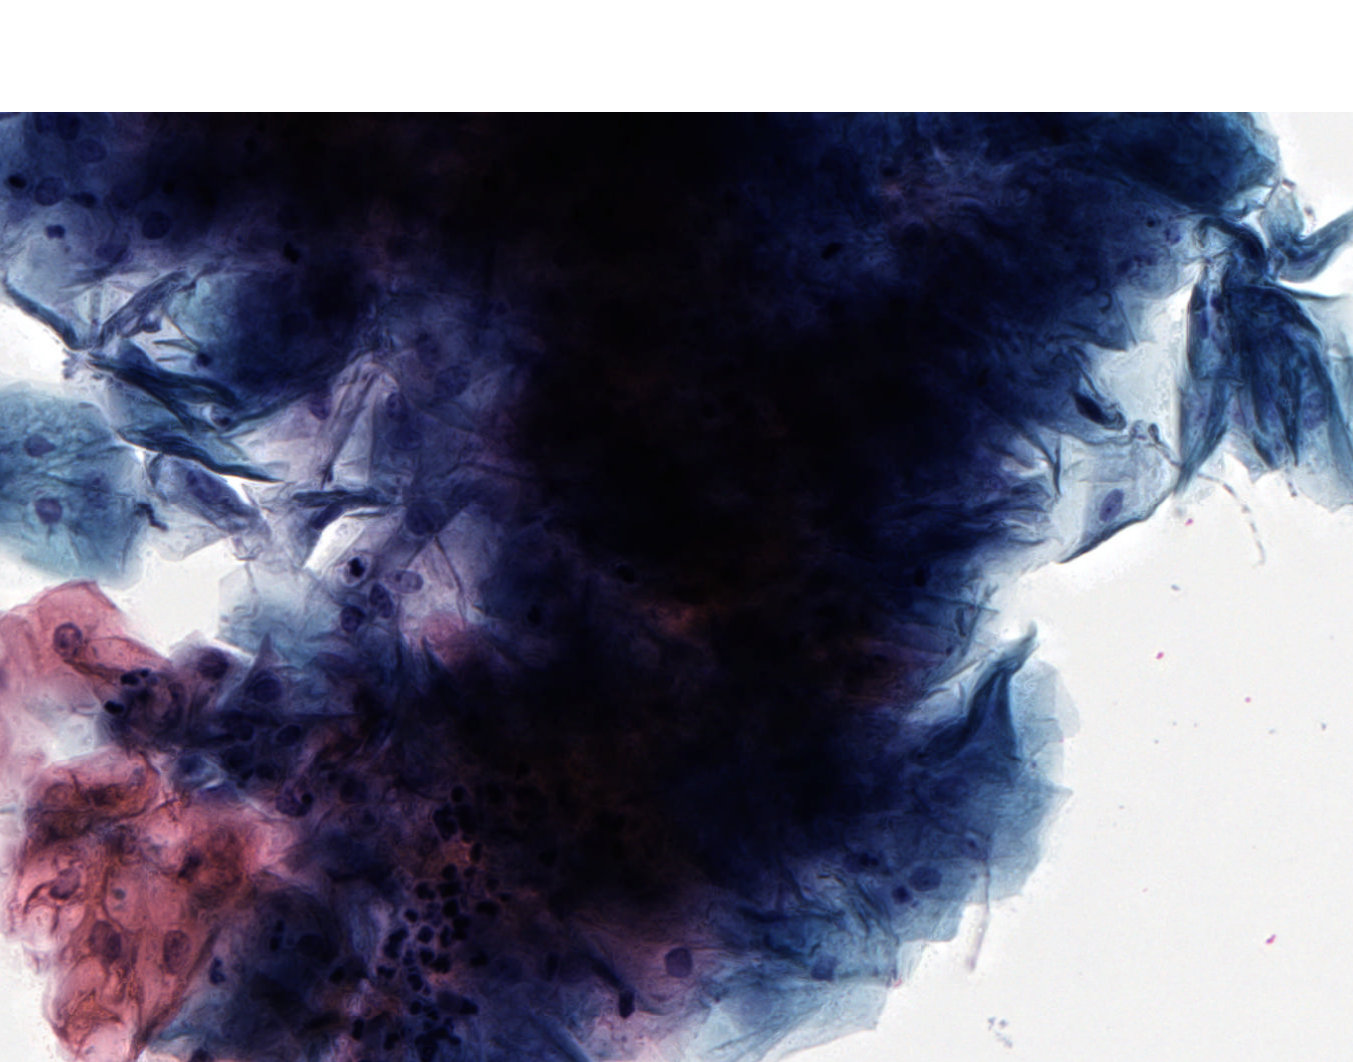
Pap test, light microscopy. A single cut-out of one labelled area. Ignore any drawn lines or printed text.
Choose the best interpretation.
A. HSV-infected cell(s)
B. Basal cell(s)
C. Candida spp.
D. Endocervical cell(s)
C. Candida spp.